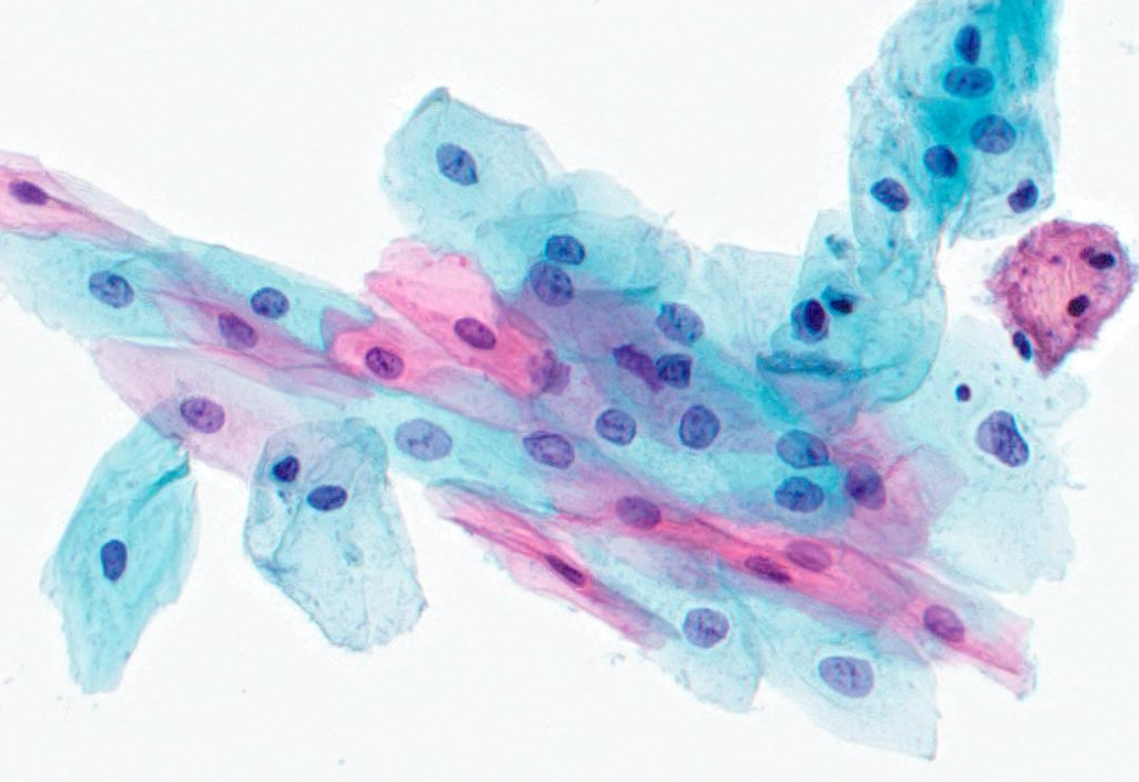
Pap test, light microscopy.
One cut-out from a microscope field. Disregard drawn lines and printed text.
Finding: squamous cell(s) with repair
Category: non-neoplastic finding